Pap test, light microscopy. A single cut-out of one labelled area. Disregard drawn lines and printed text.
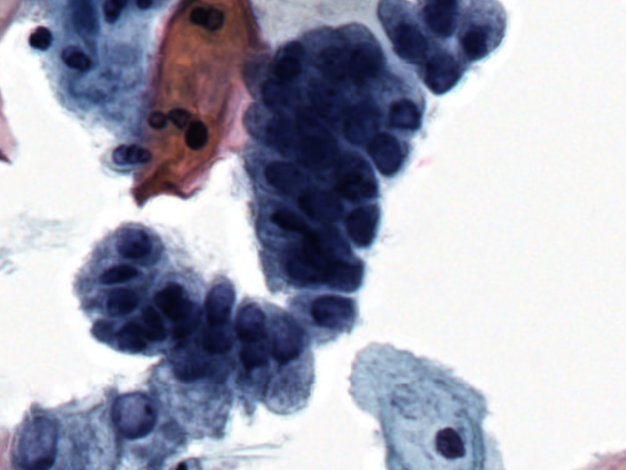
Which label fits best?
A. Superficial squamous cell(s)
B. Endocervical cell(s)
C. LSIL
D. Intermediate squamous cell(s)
B. Endocervical cell(s)